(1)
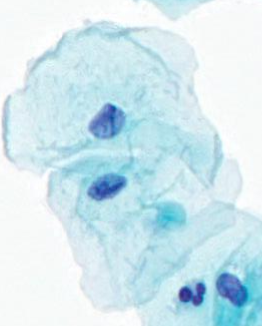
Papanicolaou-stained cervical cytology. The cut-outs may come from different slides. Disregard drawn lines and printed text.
The finding here is intermediate squamous cell(s).
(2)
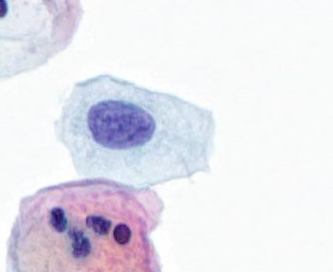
The finding here is LSIL.